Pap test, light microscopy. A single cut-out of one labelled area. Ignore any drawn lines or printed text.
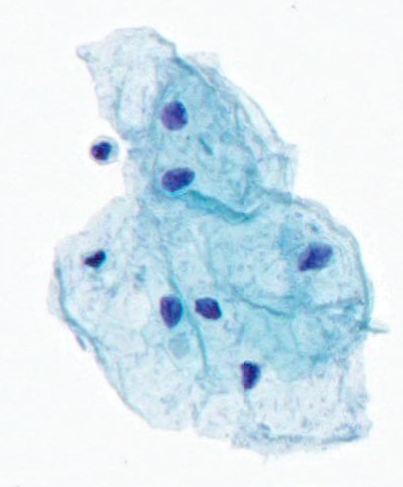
Seen here: intermediate squamous cell(s) (category: normal cellular component).